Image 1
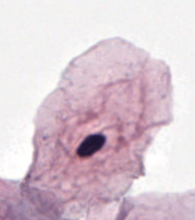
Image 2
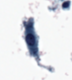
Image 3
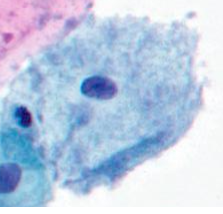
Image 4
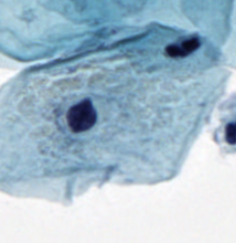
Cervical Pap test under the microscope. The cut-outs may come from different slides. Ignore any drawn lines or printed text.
{"image_1": "superficial squamous cell(s)", "image_2": "squamous cell(s) with repair", "image_3": "Gardnerella vaginalis", "image_4": "intermediate squamous cell(s)"}